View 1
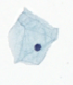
Pap test, light microscopy.
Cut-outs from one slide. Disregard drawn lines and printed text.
Interpretation: intermediate squamous cell(s).
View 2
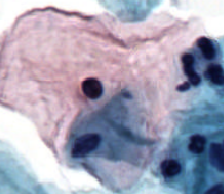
The finding here is superficial squamous cell(s).